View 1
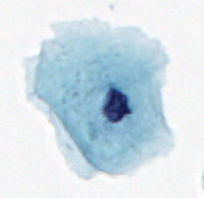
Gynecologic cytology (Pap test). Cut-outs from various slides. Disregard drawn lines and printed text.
{"finding": "intermediate squamous cell(s)", "category": "normal cellular component"}
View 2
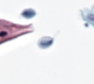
{"finding": "Trichomonas vaginalis", "category": "organism"}
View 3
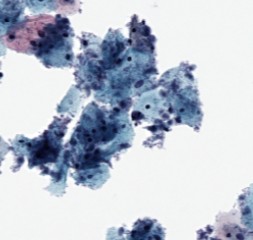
{"finding": "Gardnerella vaginalis", "category": "organism"}
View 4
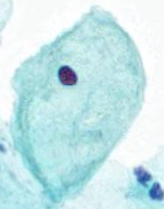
{"finding": "superficial squamous cell(s)", "category": "normal cellular component"}
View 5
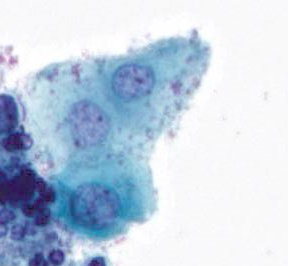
{"finding": "ASC-H", "category": "epithelial cell abnormality, squamous"}
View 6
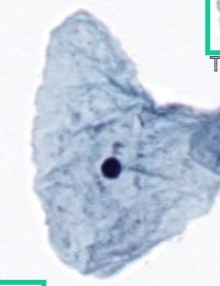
{"finding": "superficial squamous cell(s)", "category": "normal cellular component"}
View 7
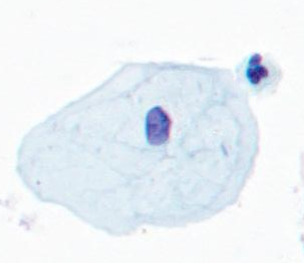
{"finding": "intermediate squamous cell(s)", "category": "normal cellular component"}
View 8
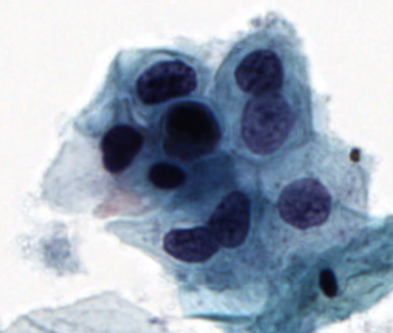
{"finding": "HSIL", "category": "epithelial cell abnormality, squamous"}